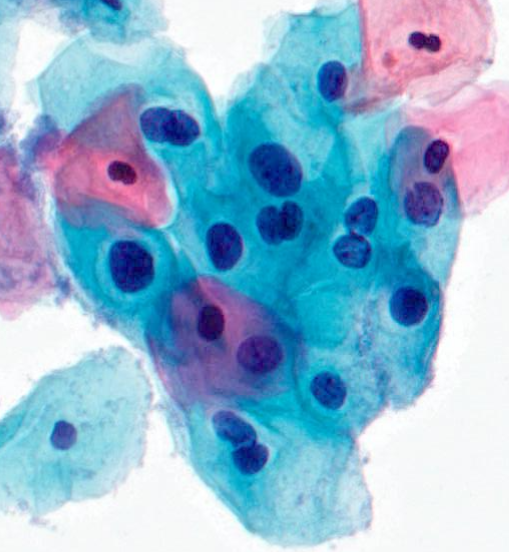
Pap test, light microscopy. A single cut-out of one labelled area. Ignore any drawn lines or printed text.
Finding: ASC-US
Category: epithelial cell abnormality, squamous